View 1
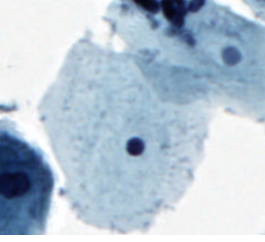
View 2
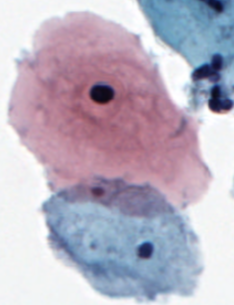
Papanicolaou-stained cervical cytology.
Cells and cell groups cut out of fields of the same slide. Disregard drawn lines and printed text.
View 1: superficial squamous cell(s)
View 2: superficial squamous cell(s)